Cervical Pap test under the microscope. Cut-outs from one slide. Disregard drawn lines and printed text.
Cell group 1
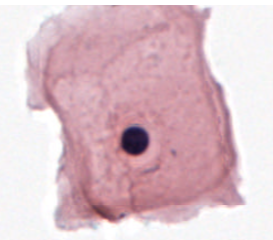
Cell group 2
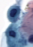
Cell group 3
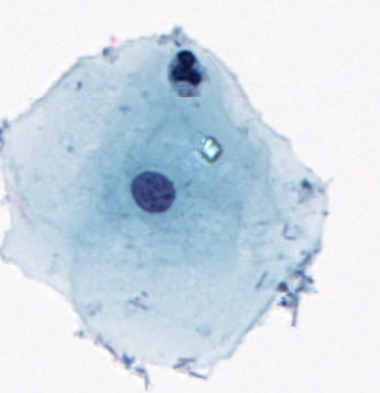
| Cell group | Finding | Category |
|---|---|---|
| 1 | superficial squamous cell(s) | normal cellular component |
| 2 | parabasal cell(s) | normal cellular component |
| 3 | intermediate squamous cell(s) | normal cellular component |